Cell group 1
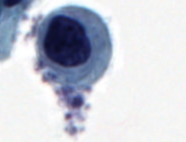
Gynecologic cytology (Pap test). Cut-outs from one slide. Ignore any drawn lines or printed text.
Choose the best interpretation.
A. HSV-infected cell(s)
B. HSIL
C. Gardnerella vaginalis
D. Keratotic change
B. HSIL
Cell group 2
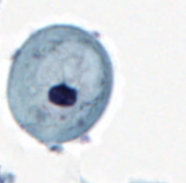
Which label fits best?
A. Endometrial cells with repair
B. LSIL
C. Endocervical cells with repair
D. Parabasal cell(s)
D. Parabasal cell(s)